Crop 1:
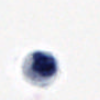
Papanicolaou-stained cervical cytology.
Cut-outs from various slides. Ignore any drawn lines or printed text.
Read as neutrophil(s).
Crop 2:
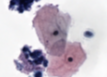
Superficial squamous cell(s). Category: normal cellular component.
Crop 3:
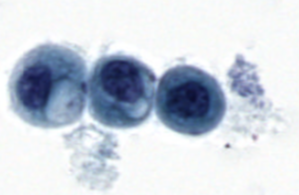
Seen here: parabasal cell(s) (category: normal cellular component).
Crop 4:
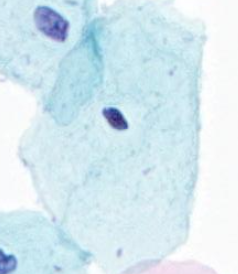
Superficial squamous cell(s). Category: normal cellular component.
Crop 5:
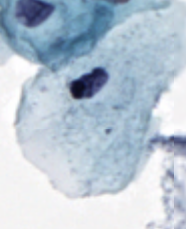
The finding here is intermediate squamous cell(s).